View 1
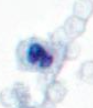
Pap test, light microscopy.
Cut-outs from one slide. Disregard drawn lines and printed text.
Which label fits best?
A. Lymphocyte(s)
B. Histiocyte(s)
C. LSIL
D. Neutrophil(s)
D. Neutrophil(s)
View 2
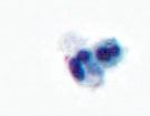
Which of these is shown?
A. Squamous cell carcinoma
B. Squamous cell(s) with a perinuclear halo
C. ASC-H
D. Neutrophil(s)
D. Neutrophil(s)